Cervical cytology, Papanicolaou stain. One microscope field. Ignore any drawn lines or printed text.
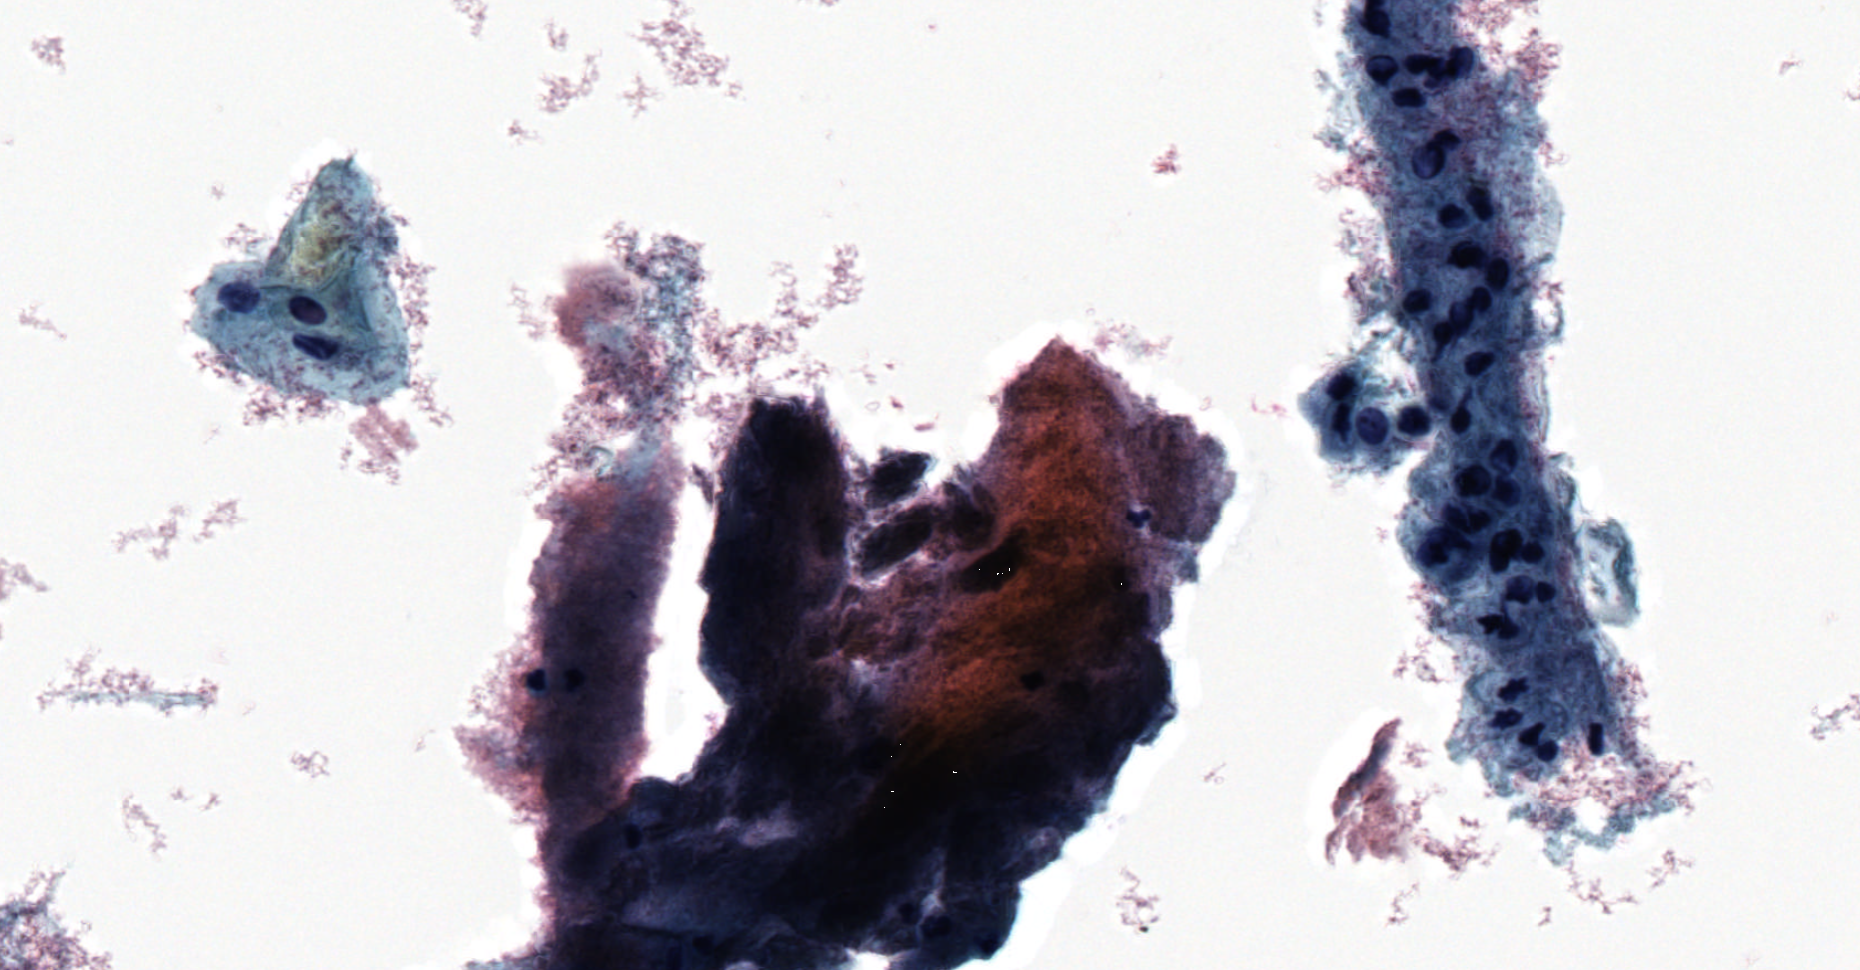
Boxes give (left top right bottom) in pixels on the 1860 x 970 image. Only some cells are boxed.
1. Intermediate squamous cell(s): (151 110 461 475)
2. Squamous metaplasia: (1283 300 1488 488)